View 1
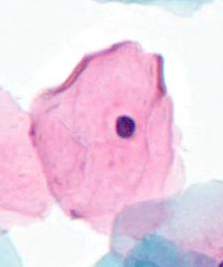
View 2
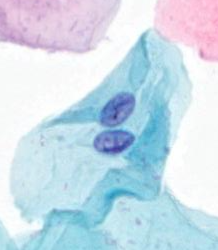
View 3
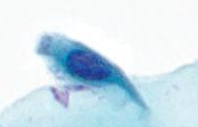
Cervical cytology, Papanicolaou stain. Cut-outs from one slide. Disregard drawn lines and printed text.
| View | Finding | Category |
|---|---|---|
| 1 | superficial squamous cell(s) | normal cellular component |
| 2 | intermediate squamous cell(s) | normal cellular component |
| 3 | squamous metaplasia | non-neoplastic finding |